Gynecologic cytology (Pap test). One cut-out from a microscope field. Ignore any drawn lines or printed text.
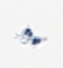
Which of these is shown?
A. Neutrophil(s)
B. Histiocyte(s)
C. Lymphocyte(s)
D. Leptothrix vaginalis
A. Neutrophil(s)